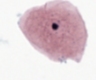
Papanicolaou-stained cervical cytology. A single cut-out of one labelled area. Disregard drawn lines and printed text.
Superficial squamous cell(s). Category: normal cellular component.